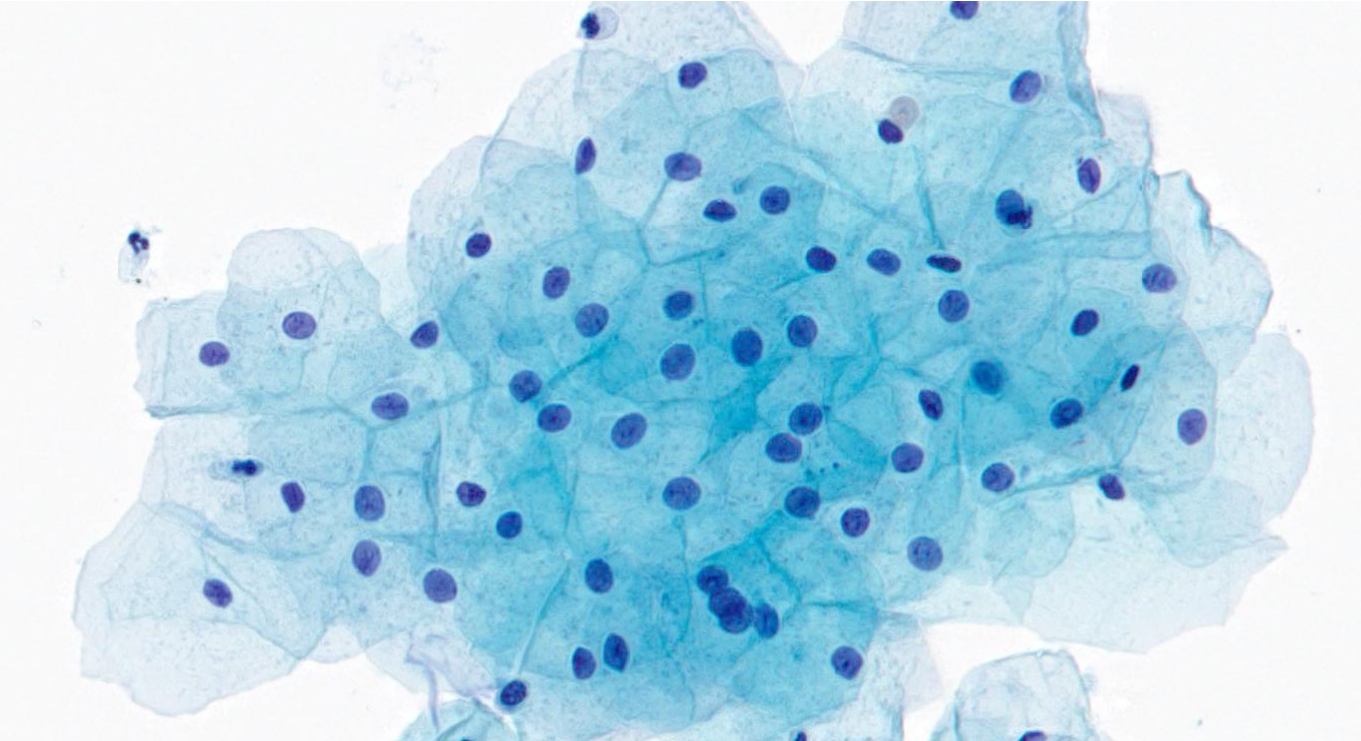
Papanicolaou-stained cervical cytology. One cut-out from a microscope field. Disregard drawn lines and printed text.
{"finding": "intermediate squamous cell(s)", "category": "normal cellular component"}